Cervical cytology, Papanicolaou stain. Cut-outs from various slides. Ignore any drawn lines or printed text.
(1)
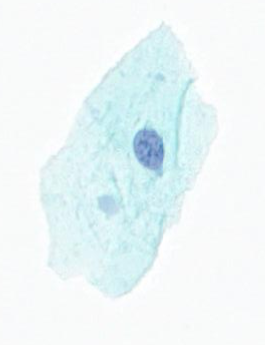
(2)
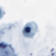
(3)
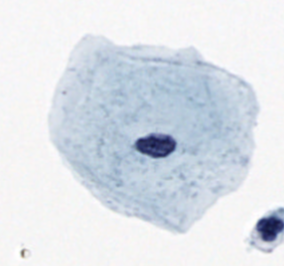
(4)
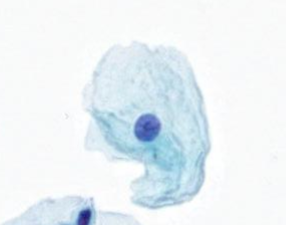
{"image_1": "intermediate squamous cell(s)", "image_2": "parabasal cell(s)", "image_3": "intermediate squamous cell(s)", "image_4": "intermediate squamous cell(s)"}